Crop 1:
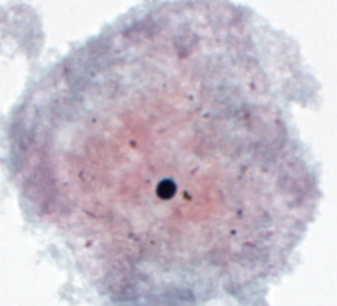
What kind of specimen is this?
Cervical Pap test under the microscope.
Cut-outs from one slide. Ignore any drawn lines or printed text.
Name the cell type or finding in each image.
Superficial squamous cell(s).
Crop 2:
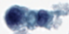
HSIL. Category: epithelial cell abnormality, squamous.
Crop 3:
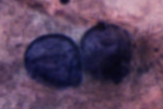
Interpretation: endometrial cells.